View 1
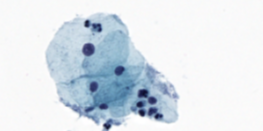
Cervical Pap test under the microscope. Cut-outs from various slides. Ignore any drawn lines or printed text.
Seen here: intermediate squamous cell(s) (category: normal cellular component).
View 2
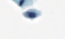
This shows endocervical cell(s).
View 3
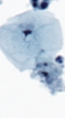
Interpretation: superficial squamous cell(s).
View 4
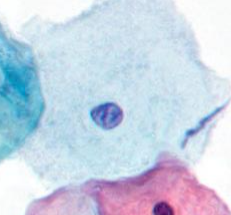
This shows intermediate squamous cell(s).
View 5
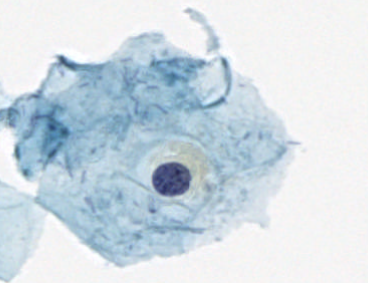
Intermediate squamous cell(s). Category: normal cellular component.